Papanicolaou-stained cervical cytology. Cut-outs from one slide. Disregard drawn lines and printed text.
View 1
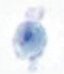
Trichomonas vaginalis.
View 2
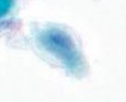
Interpretation: Trichomonas vaginalis.
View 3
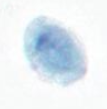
This shows Trichomonas vaginalis.
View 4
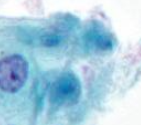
The finding here is Trichomonas vaginalis.